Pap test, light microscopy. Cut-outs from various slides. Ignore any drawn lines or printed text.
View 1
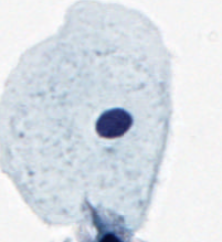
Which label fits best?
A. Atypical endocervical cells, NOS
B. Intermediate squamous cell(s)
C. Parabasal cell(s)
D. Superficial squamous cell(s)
B. Intermediate squamous cell(s)
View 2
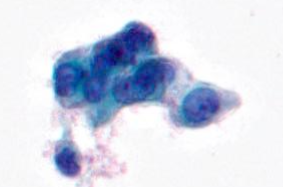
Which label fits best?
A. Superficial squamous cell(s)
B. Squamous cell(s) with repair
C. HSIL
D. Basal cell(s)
C. HSIL